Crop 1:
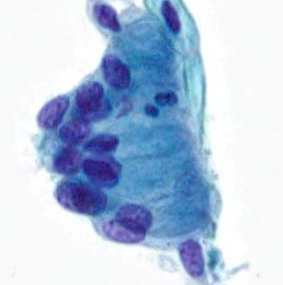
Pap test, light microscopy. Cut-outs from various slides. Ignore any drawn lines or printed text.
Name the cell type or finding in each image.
Read as endocervical glandular cell(s).
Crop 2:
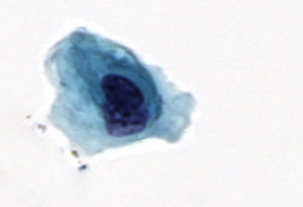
Seen here: atypical squamous cells of undetermined significance (ASC-US) (category: epithelial cell abnormality, squamous).
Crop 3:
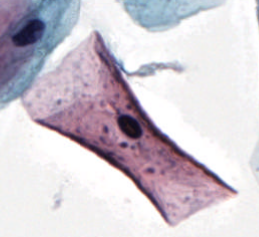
Superficial squamous cell(s). Category: normal cellular component.
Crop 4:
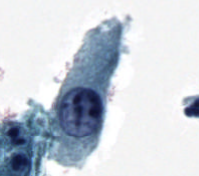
This shows low-grade squamous intraepithelial lesion (LSIL).
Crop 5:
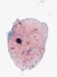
Superficial squamous cell(s). Category: normal cellular component.
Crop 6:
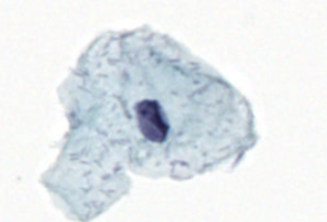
Read as intermediate squamous cell(s).